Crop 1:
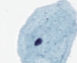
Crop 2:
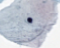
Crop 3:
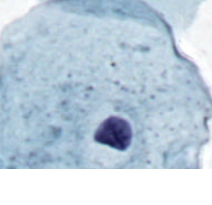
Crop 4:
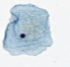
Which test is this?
Gynecologic cytology (Pap test).
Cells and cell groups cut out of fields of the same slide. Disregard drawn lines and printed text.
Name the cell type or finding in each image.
Crop 1: superficial squamous cell(s)
Crop 2: superficial squamous cell(s)
Crop 3: intermediate squamous cell(s)
Crop 4: superficial squamous cell(s)